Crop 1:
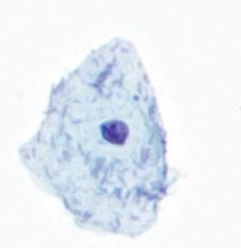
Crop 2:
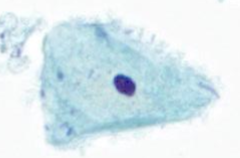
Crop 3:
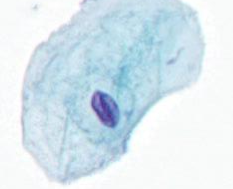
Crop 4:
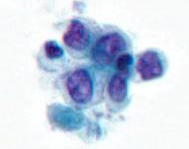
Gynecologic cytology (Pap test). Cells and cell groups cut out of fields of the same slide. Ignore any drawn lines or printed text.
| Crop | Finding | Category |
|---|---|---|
| 1 | intermediate squamous cell(s) | normal cellular component |
| 2 | superficial squamous cell(s) | normal cellular component |
| 3 | intermediate squamous cell(s) | normal cellular component |
| 4 | atypical endocervical cells, NOS | epithelial cell abnormality, glandular |